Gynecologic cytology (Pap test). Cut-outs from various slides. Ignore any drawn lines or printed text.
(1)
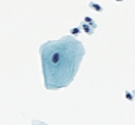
Intermediate squamous cell(s).
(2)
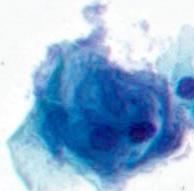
Seen here: shift in flora suggestive of bacterial vaginosis (category: organism).
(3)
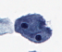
Read as shift in flora suggestive of bacterial vaginosis.
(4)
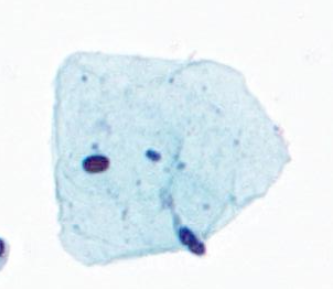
The finding here is superficial squamous cell(s).
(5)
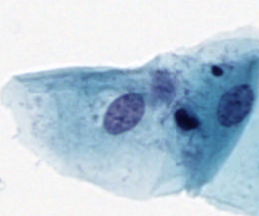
This shows intermediate squamous cell(s).